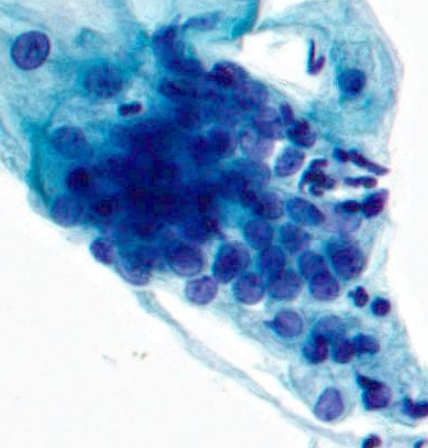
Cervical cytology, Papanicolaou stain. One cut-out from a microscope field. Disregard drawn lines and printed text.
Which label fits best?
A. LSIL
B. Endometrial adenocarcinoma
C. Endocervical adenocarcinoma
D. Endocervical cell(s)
D. Endocervical cell(s)